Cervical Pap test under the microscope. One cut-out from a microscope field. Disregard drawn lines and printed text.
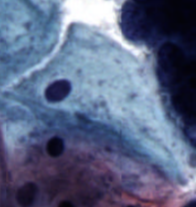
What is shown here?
The finding here is intermediate squamous cell(s).